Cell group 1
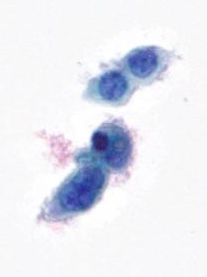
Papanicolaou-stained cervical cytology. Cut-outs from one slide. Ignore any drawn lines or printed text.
Read as high-grade squamous intraepithelial lesion (HSIL).
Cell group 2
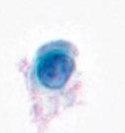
Read as high-grade squamous intraepithelial lesion (HSIL).
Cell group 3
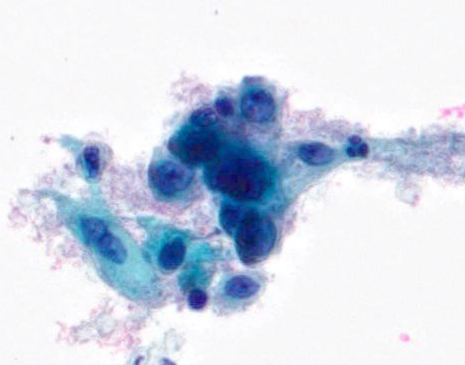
The finding here is high-grade squamous intraepithelial lesion (HSIL).
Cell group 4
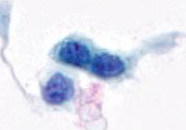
This shows high-grade squamous intraepithelial lesion (HSIL).
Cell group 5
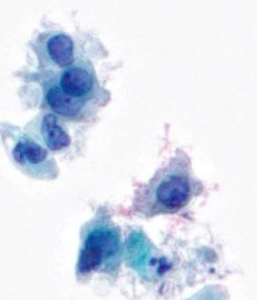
Seen here: high-grade squamous intraepithelial lesion (HSIL) (category: epithelial cell abnormality, squamous).